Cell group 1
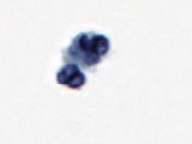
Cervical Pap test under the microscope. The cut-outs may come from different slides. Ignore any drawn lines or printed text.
Finding: neutrophil(s)
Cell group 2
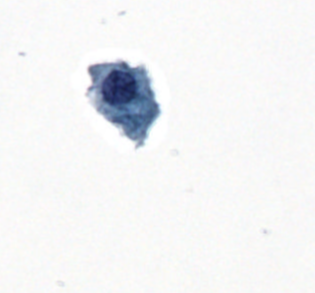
Finding: parabasal cell(s)
Category: normal cellular component
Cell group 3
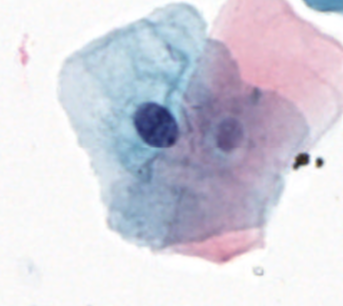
Finding: intermediate squamous cell(s)
Category: normal cellular component
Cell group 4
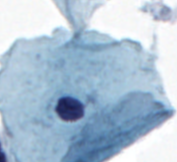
Finding: intermediate squamous cell(s)
Category: normal cellular component
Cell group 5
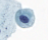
Finding: squamous metaplasia
Category: non-neoplastic finding
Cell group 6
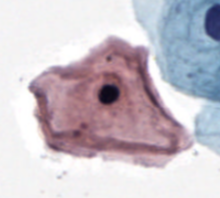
Finding: superficial squamous cell(s)
Category: normal cellular component